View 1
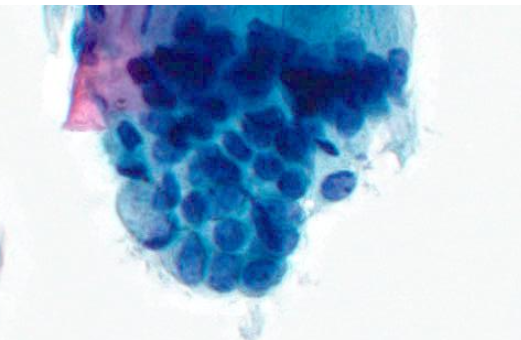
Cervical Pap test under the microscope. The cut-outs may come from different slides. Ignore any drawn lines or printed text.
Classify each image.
The finding here is endocervical glandular cell(s).
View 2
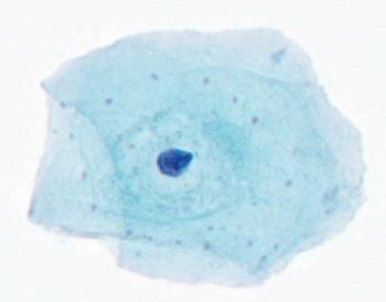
Superficial squamous cell(s).
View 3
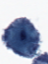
This shows Gardnerella vaginalis (shift in flora suggestive of bacterial vaginosis).
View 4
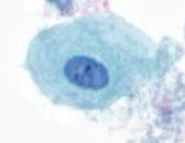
Read as intermediate squamous cell(s).
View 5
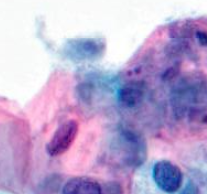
Trichomonas vaginalis. Category: organism.